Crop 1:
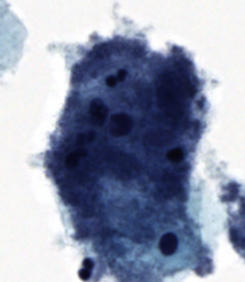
Papanicolaou-stained cervical cytology.
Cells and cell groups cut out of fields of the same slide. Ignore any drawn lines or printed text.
Finding: Gardnerella vaginalis (shift in flora suggestive of bacterial vaginosis)
Category: organism
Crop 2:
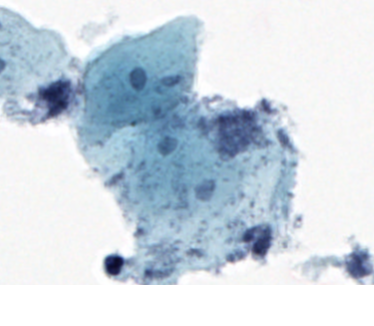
Finding: Gardnerella vaginalis (shift in flora suggestive of bacterial vaginosis)
Category: organism
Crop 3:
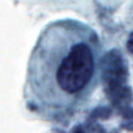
Finding: ASC-H
Category: epithelial cell abnormality, squamous
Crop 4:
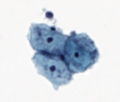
Finding: Gardnerella vaginalis (shift in flora suggestive of bacterial vaginosis)
Category: organism
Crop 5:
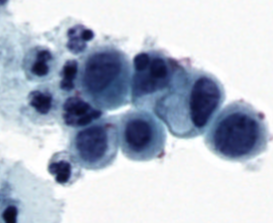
Finding: ASC-H
Category: epithelial cell abnormality, squamous